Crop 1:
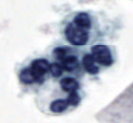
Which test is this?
Cervical cytology, Papanicolaou stain.
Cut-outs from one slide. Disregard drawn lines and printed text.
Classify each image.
The finding here is polymorphonuclear neutrophil(s).
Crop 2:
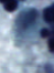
This shows Trichomonas vaginalis.
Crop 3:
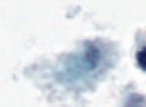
This shows Trichomonas vaginalis.
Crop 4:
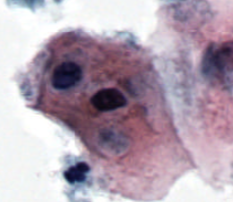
This shows ASC-US.
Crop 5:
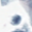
This shows Trichomonas vaginalis.